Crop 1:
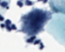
Cervical Pap test under the microscope.
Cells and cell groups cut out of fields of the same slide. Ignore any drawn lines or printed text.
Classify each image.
This shows Actinomyces spp.
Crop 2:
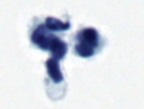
Read as polymorphonuclear neutrophil(s).
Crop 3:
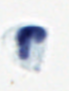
Polymorphonuclear neutrophil(s).
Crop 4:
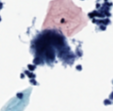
The finding here is Actinomyces spp.